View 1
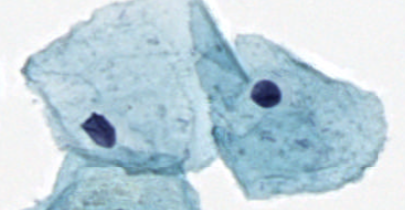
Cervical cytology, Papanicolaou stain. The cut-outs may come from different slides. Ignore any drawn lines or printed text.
Seen here: intermediate squamous cell(s) (category: normal cellular component).
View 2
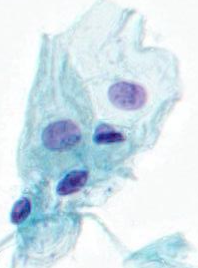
This shows intermediate squamous cell(s).
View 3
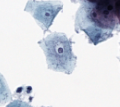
Read as squamous cell(s) with a perinuclear halo.